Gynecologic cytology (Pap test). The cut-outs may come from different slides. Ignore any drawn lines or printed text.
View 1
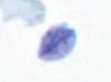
Finding: lymphocyte(s)
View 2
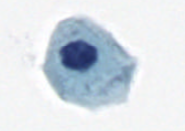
Finding: atypical squamous cells of undetermined significance (ASC-US)
Category: epithelial cell abnormality, squamous